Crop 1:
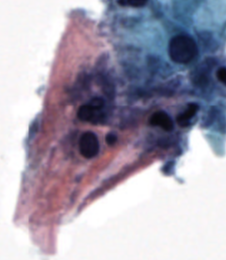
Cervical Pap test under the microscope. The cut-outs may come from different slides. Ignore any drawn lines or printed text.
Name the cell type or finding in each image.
Superficial squamous cell(s).
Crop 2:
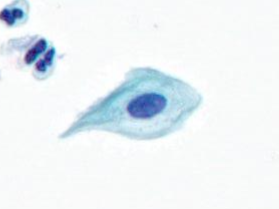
Interpretation: atypical squamous cells, cannot exclude HSIL (ASC-H).
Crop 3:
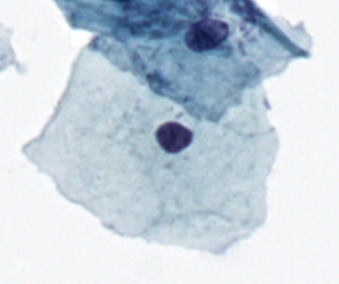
The finding here is intermediate squamous cell(s).
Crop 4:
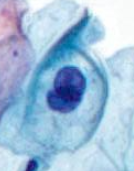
Interpretation: LSIL.
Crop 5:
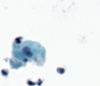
Read as intermediate squamous cell(s).
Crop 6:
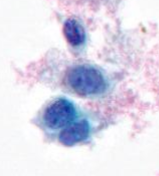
This shows high-grade squamous intraepithelial lesion (HSIL).
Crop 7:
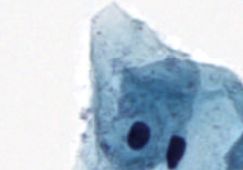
Seen here: superficial squamous cell(s) (category: normal cellular component).
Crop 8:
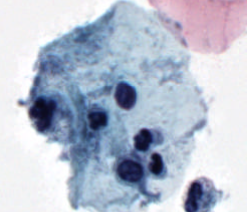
Superficial squamous cell(s).